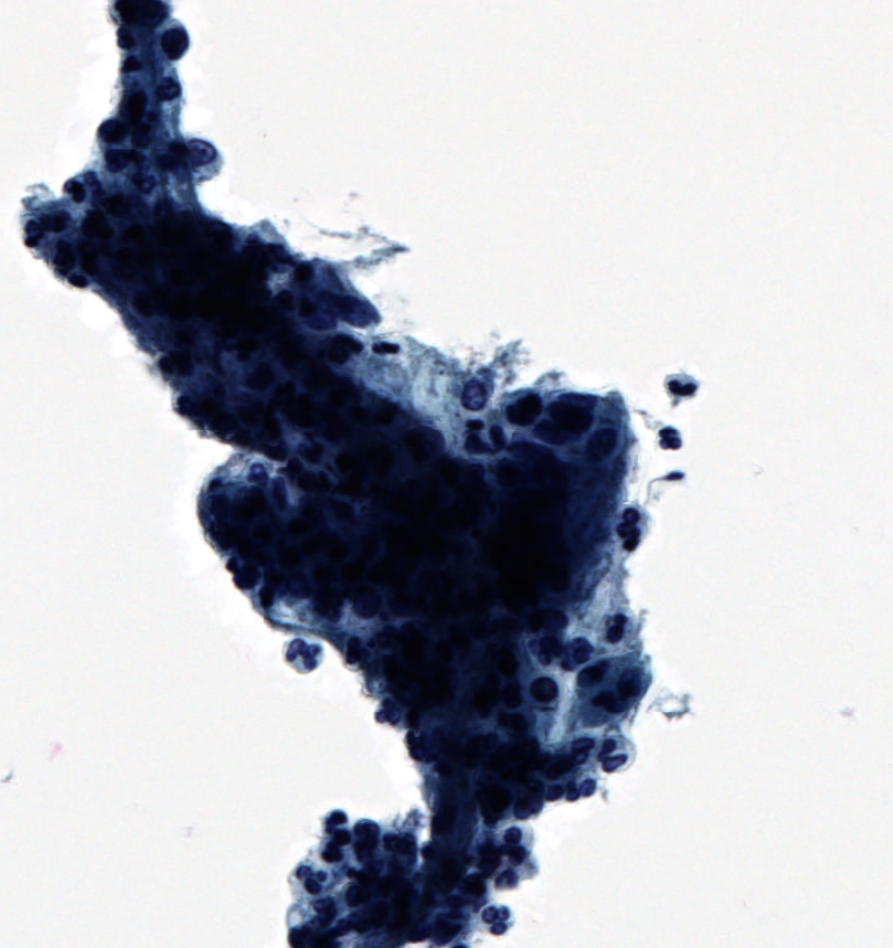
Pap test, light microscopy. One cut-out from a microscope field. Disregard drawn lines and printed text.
Interpretation: polymorphonuclear neutrophil(s).